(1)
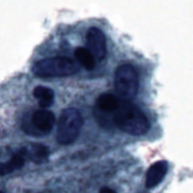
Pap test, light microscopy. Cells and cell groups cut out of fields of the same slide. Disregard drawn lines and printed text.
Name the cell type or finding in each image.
The finding here is endometrial cells with repair.
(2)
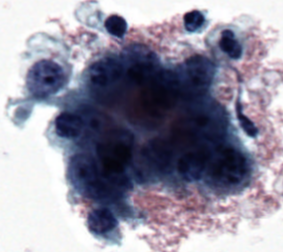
Read as endometrial adenocarcinoma.
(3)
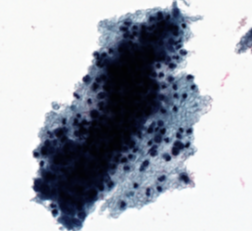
Interpretation: neutrophil(s).
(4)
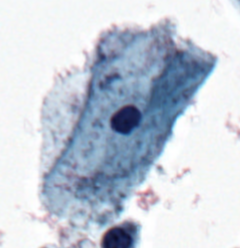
The finding here is intermediate squamous cell(s).
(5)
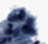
Interpretation: endometrial cells with repair.